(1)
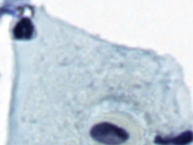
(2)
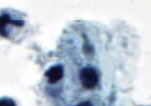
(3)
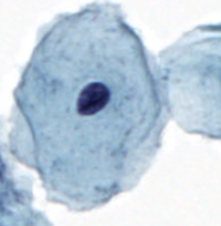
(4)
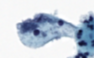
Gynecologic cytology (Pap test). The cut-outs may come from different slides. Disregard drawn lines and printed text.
Image 1: intermediate squamous cell(s)
Image 2: polymorphonuclear neutrophil(s)
Image 3: intermediate squamous cell(s)
Image 4: Gardnerella vaginalis